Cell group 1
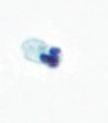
Pap test, light microscopy.
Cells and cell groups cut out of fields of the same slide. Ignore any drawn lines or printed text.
{"finding": "neutrophil(s)"}
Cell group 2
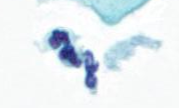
{"finding": "neutrophil(s)"}
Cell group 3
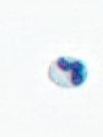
{"finding": "neutrophil(s)"}
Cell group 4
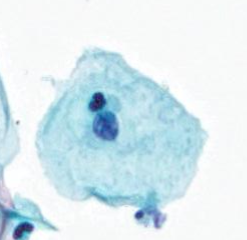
{"finding": "intermediate squamous cell(s)", "category": "normal cellular component"}
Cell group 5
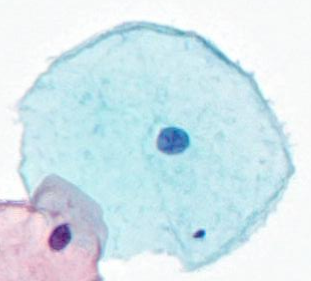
{"finding": "intermediate squamous cell(s)", "category": "normal cellular component"}
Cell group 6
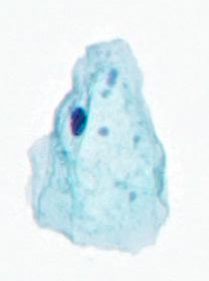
{"finding": "superficial squamous cell(s)", "category": "normal cellular component"}